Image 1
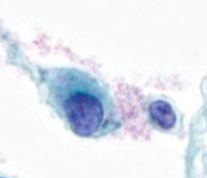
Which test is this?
Cervical cytology, Papanicolaou stain.
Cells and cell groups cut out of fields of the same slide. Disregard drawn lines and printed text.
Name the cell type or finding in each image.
HSIL. Category: epithelial cell abnormality, squamous.
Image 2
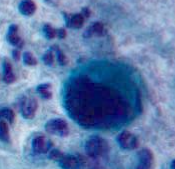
The finding here is squamous cell carcinoma.
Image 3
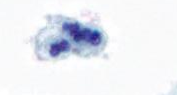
Interpretation: neutrophil(s).